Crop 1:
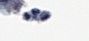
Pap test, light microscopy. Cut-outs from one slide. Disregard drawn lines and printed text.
Finding: neutrophil(s)
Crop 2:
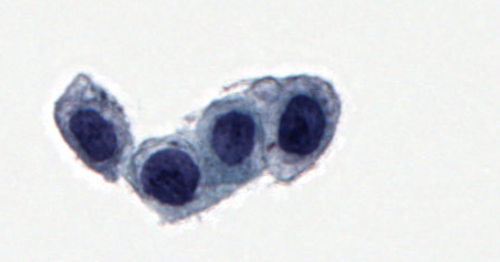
Finding: atypical squamous cells, cannot exclude HSIL (ASC-H)
Category: epithelial cell abnormality, squamous
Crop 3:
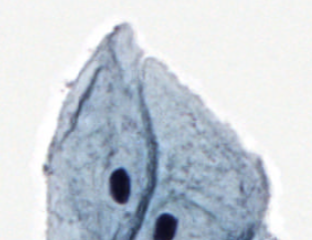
Finding: intermediate squamous cell(s)
Category: normal cellular component
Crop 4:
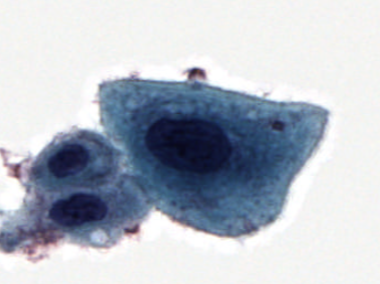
Finding: atypical squamous cells, cannot exclude HSIL (ASC-H)
Category: epithelial cell abnormality, squamous
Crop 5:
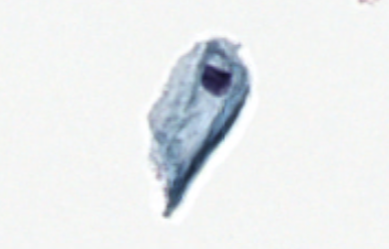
Finding: intermediate squamous cell(s)
Category: normal cellular component
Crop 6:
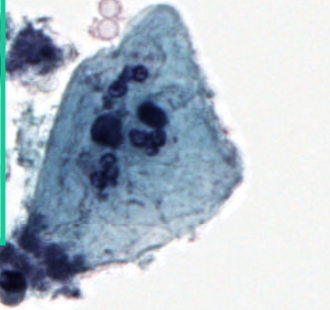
Finding: intermediate squamous cell(s)
Category: normal cellular component